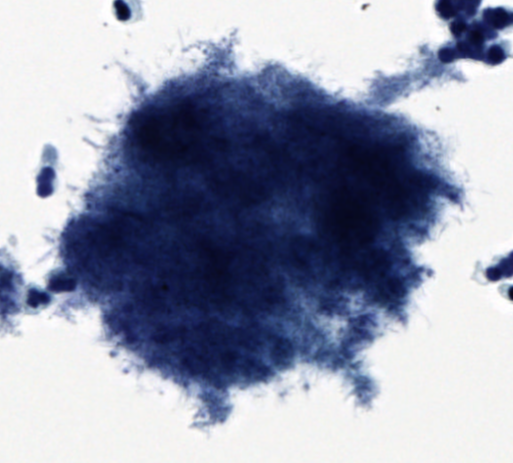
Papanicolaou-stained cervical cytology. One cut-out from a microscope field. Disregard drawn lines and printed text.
{"finding": "Actinomyces spp.", "category": "organism"}